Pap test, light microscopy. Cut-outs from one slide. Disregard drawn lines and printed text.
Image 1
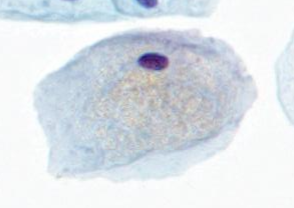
Superficial squamous cell(s). Category: normal cellular component.
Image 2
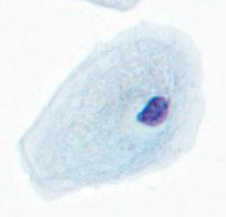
Intermediate squamous cell(s).
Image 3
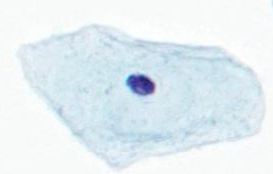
The finding here is intermediate squamous cell(s).
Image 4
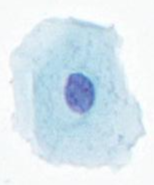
Seen here: intermediate squamous cell(s) (category: normal cellular component).
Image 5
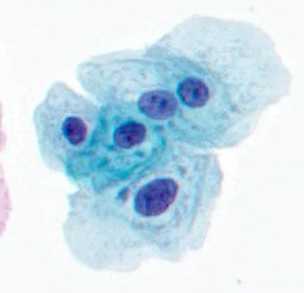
This shows ASC-US.
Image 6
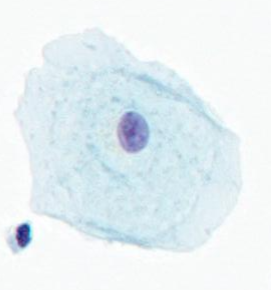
Read as intermediate squamous cell(s).
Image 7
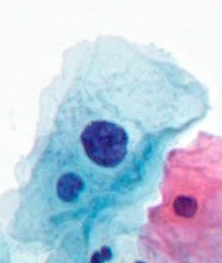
The finding here is ASC-US.
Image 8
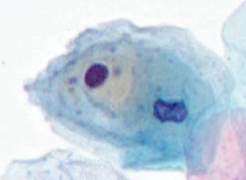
Seen here: intermediate squamous cell(s) (category: normal cellular component).